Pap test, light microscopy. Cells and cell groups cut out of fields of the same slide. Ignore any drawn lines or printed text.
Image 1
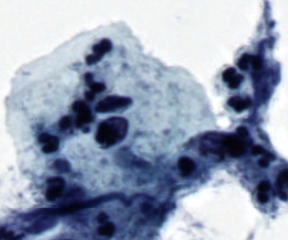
Intermediate squamous cell(s).
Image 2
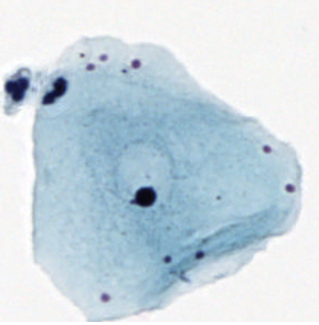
Superficial squamous cell(s). Category: normal cellular component.
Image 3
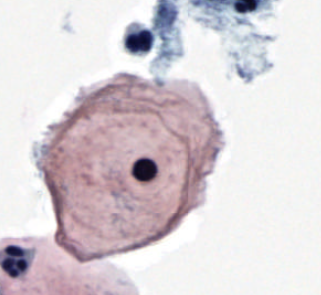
This shows superficial squamous cell(s).
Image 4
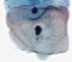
Intermediate squamous cell(s).
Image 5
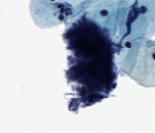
The finding here is bacteria morphologically consistent with Actinomyces spp.